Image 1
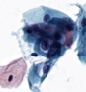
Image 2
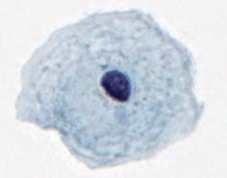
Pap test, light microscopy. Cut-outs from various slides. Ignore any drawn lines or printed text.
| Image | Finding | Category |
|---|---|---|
| 1 | LSIL | epithelial cell abnormality, squamous |
| 2 | intermediate squamous cell(s) | normal cellular component |